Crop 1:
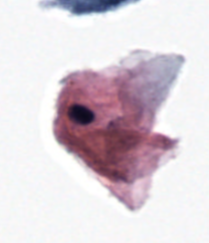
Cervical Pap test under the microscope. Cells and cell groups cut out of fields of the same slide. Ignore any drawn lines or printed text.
Finding: superficial squamous cell(s)
Category: normal cellular component
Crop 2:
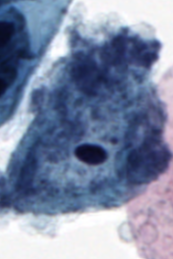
Finding: Gardnerella vaginalis (shift in flora suggestive of bacterial vaginosis)
Category: organism